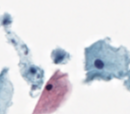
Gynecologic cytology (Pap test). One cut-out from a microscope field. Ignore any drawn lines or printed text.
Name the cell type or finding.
The finding here is Trichomonas vaginalis.